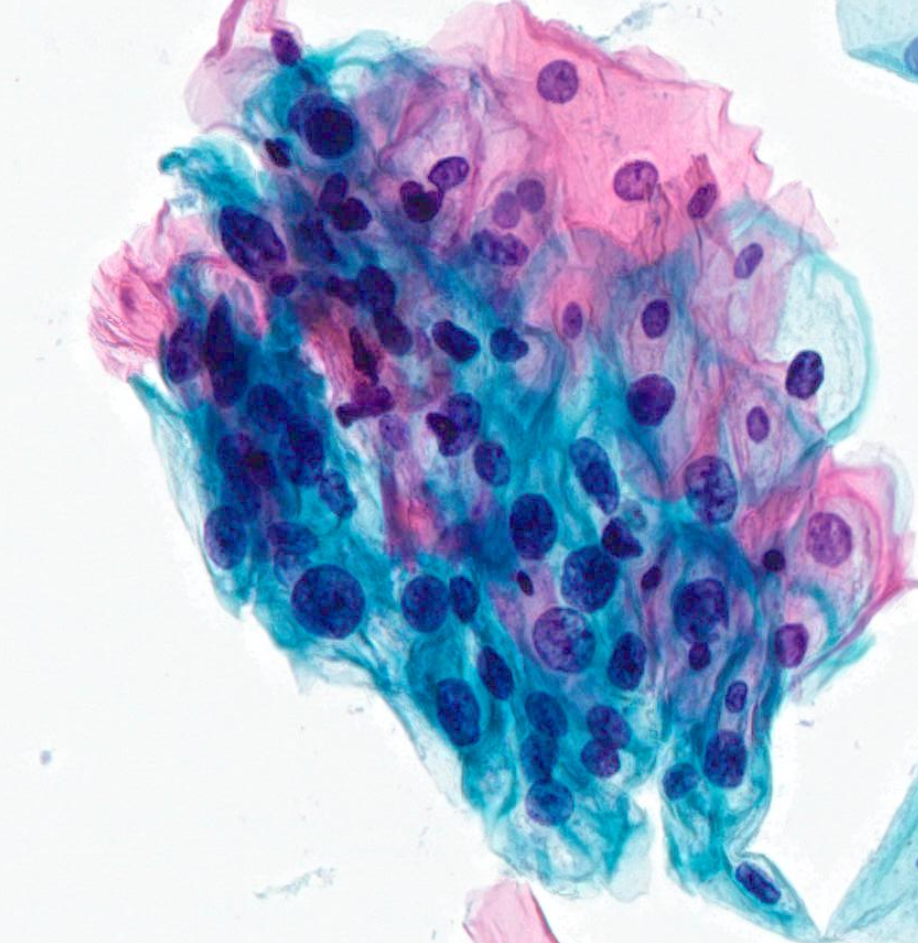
Cervical Pap test under the microscope.
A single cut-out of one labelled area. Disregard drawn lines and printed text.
Finding: low-grade squamous intraepithelial lesion (LSIL)
Category: epithelial cell abnormality, squamous